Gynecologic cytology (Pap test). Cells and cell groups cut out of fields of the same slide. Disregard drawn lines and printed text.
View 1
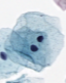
Seen here: intermediate squamous cell(s) (category: normal cellular component).
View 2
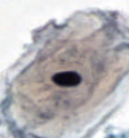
Read as superficial squamous cell(s).
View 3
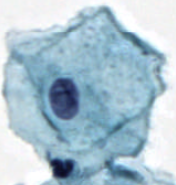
Seen here: intermediate squamous cell(s) (category: normal cellular component).
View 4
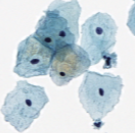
Interpretation: intermediate squamous cell(s).
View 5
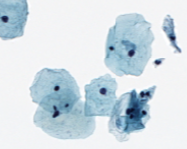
Intermediate squamous cell(s).